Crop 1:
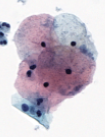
Cervical cytology, Papanicolaou stain.
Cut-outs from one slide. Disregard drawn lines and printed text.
Finding: Gardnerella vaginalis
Category: organism
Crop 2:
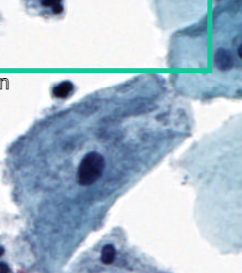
Finding: Gardnerella vaginalis
Category: organism
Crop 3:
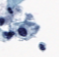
Finding: ASC-US
Category: epithelial cell abnormality, squamous
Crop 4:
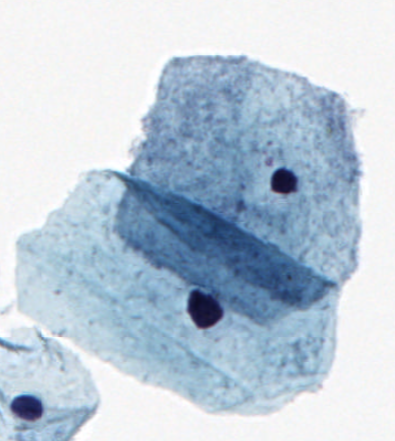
Finding: Gardnerella vaginalis
Category: organism
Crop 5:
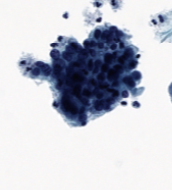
Finding: atypical squamous cells, cannot exclude HSIL (ASC-H)
Category: epithelial cell abnormality, squamous
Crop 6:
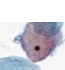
Finding: Gardnerella vaginalis
Category: organism
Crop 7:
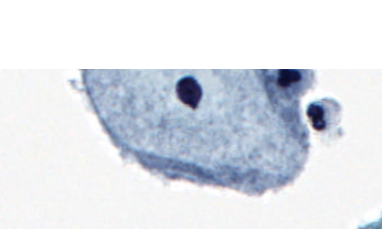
Finding: superficial squamous cell(s)
Category: normal cellular component
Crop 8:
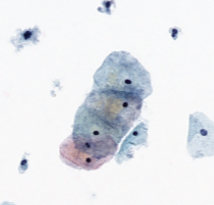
Finding: Gardnerella vaginalis
Category: organism